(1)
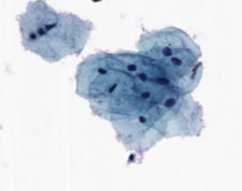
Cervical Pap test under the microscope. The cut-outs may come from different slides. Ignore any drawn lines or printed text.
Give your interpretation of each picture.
Read as intermediate squamous cell(s).
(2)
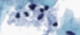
Read as neutrophil(s).
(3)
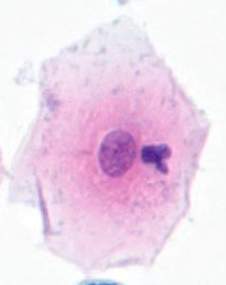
Superficial squamous cell(s).